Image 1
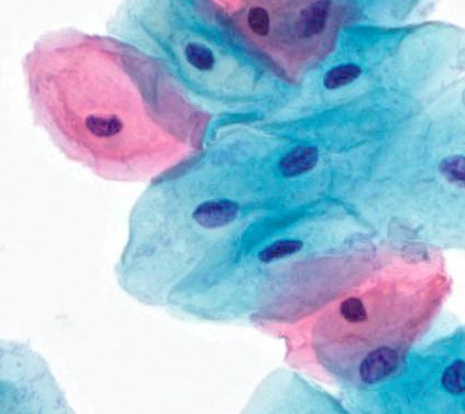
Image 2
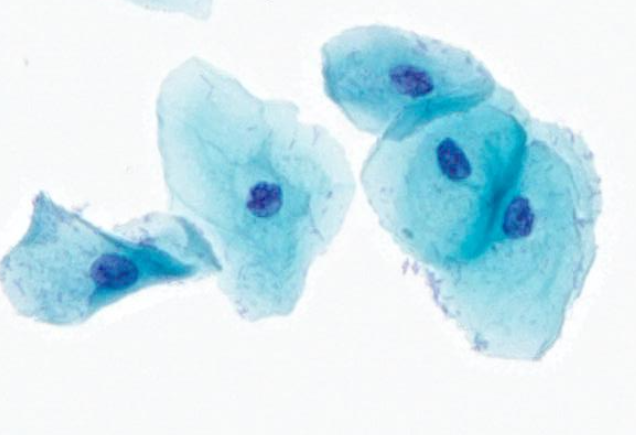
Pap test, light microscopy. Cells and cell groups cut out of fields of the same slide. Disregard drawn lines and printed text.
Image 1: superficial squamous cell(s)
Image 2: intermediate squamous cell(s)